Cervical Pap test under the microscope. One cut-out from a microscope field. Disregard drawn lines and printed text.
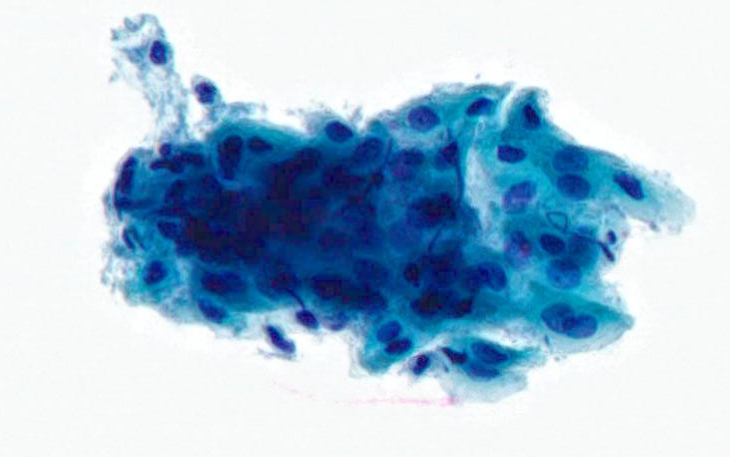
Seen here: squamous metaplasia (category: non-neoplastic finding).